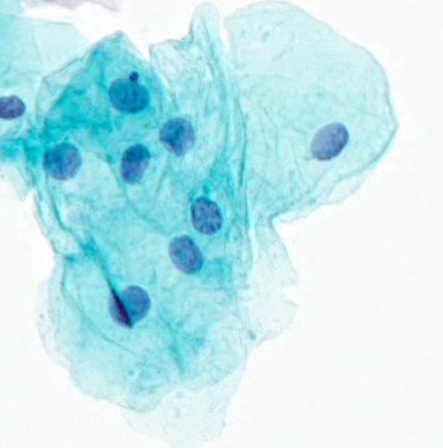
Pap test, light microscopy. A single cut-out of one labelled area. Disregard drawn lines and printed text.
Read as intermediate squamous cell(s).